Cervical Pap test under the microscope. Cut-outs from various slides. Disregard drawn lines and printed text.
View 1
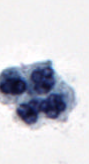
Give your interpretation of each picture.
This shows neutrophil(s).
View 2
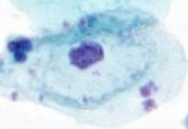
Read as superficial squamous cell(s).
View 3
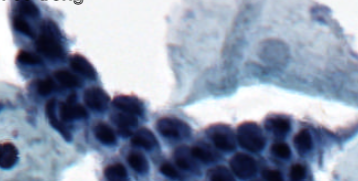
Endocervical glandular cell(s). Category: normal cellular component.